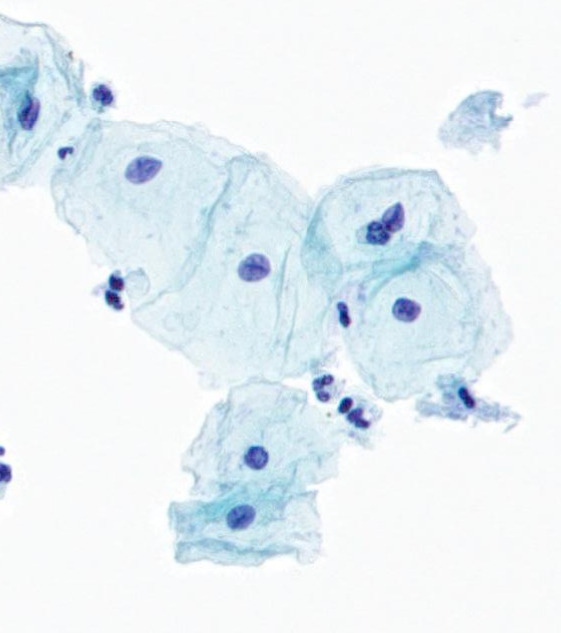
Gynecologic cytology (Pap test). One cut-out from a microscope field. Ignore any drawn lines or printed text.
Read as intermediate squamous cell(s).